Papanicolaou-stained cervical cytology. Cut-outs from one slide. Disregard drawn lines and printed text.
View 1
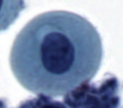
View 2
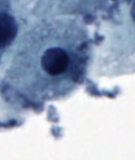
View 1: parabasal cell(s)
View 2: parabasal cell(s)